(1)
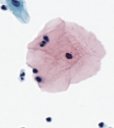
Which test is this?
Cervical Pap test under the microscope.
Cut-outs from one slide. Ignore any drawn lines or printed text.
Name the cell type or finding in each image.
Seen here: superficial squamous cell(s) (category: normal cellular component).
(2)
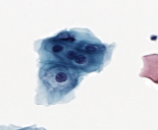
This shows atypical squamous cells of undetermined significance (ASC-US).
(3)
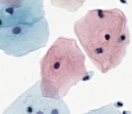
Superficial squamous cell(s).
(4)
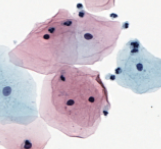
Superficial squamous cell(s). Category: normal cellular component.